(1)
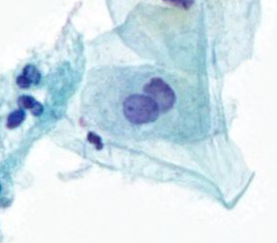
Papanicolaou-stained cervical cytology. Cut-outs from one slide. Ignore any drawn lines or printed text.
Seen here: intermediate squamous cell(s) (category: normal cellular component).
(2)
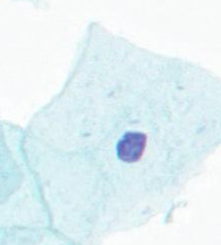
Intermediate squamous cell(s).